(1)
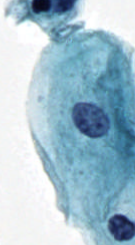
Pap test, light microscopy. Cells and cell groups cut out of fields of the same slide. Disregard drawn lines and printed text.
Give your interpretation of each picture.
Interpretation: intermediate squamous cell(s).
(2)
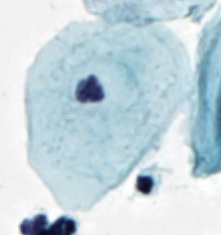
Interpretation: intermediate squamous cell(s).
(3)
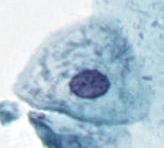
Intermediate squamous cell(s).
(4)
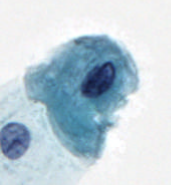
The finding here is intermediate squamous cell(s).
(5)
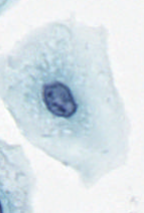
Intermediate squamous cell(s). Category: normal cellular component.